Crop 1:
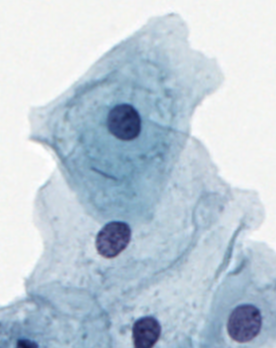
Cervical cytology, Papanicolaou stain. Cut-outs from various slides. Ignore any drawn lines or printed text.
Seen here: intermediate squamous cell(s) (category: normal cellular component).
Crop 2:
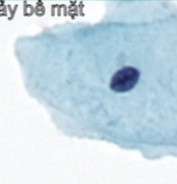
Seen here: intermediate squamous cell(s) (category: normal cellular component).
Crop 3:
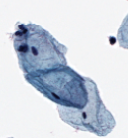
Interpretation: intermediate squamous cell(s).
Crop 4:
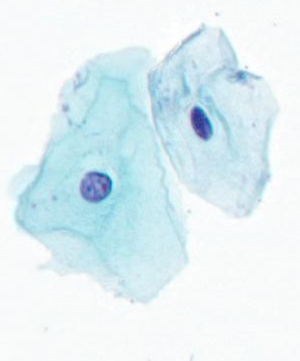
Intermediate squamous cell(s). Category: normal cellular component.
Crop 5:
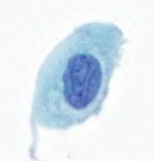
ASC-H.